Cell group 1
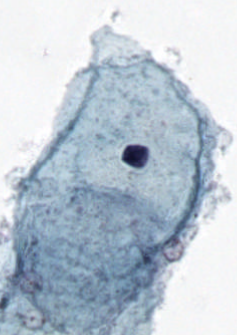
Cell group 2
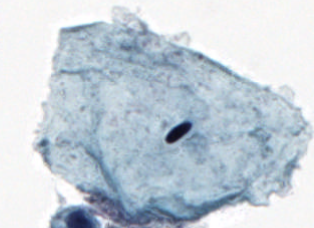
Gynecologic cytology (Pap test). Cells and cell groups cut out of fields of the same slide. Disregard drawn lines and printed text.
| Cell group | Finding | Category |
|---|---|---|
| 1 | superficial squamous cell(s) | normal cellular component |
| 2 | superficial squamous cell(s) | normal cellular component |